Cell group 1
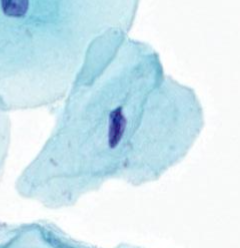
Pap test, light microscopy.
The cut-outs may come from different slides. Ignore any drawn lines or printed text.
Finding: superficial squamous cell(s)
Category: normal cellular component
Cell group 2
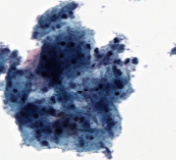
Finding: shift in flora suggestive of bacterial vaginosis
Category: organism
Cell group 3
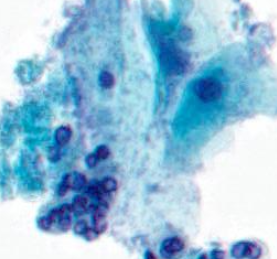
Finding: shift in flora suggestive of bacterial vaginosis
Category: organism
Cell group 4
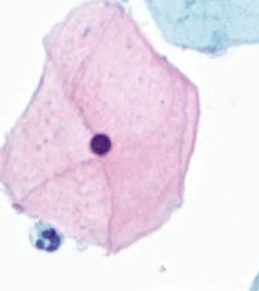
Finding: superficial squamous cell(s)
Category: normal cellular component
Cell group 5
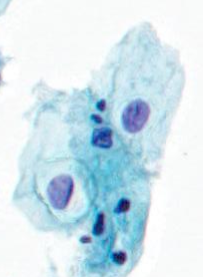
Finding: atypical squamous cells of undetermined significance (ASC-US)
Category: epithelial cell abnormality, squamous
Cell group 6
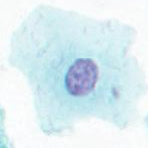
Finding: intermediate squamous cell(s)
Category: normal cellular component